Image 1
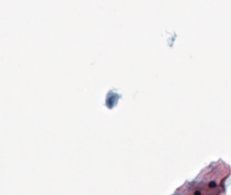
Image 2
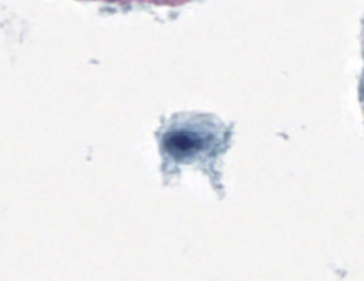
Cervical Pap test under the microscope.
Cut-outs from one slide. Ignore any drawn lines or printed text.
Image 1: Trichomonas vaginalis
Image 2: Trichomonas vaginalis